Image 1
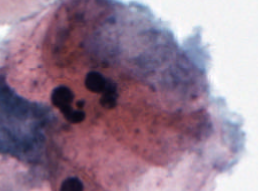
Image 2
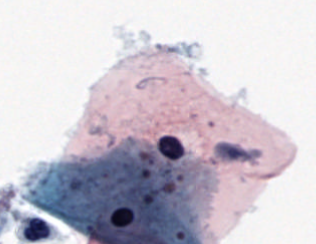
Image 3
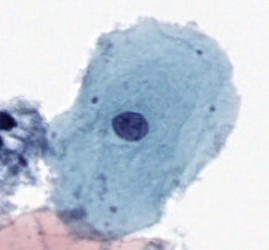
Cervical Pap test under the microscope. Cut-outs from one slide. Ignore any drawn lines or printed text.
Image 1: superficial squamous cell(s)
Image 2: superficial squamous cell(s)
Image 3: superficial squamous cell(s)